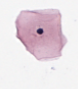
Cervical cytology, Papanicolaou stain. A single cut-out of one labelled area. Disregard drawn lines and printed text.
{"finding": "superficial squamous cell(s)", "category": "normal cellular component"}